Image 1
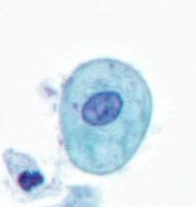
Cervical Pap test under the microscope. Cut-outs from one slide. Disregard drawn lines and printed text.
Finding: squamous metaplasia
Category: non-neoplastic finding
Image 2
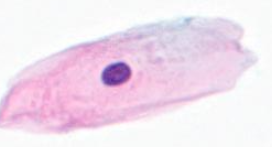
Finding: superficial squamous cell(s)
Category: normal cellular component
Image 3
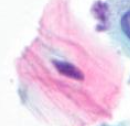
Finding: superficial squamous cell(s)
Category: normal cellular component
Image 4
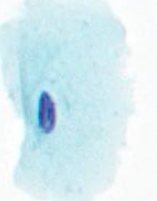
Finding: superficial squamous cell(s)
Category: normal cellular component